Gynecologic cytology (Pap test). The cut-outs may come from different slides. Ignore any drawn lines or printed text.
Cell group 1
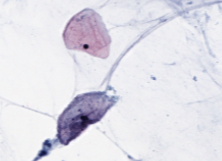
Seen here: superficial squamous cell(s) (category: normal cellular component).
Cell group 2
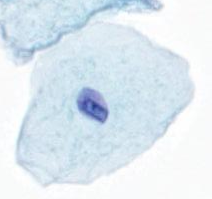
Seen here: intermediate squamous cell(s) (category: normal cellular component).
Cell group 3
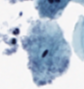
The finding here is Gardnerella vaginalis.
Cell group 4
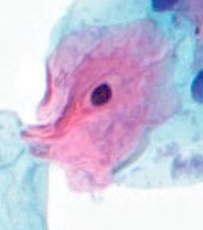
Interpretation: superficial squamous cell(s).
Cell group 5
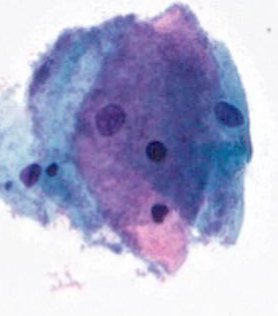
Seen here: Gardnerella vaginalis (category: organism).